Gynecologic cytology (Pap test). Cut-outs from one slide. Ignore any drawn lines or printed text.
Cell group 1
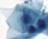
{"finding": "LSIL", "category": "epithelial cell abnormality, squamous"}
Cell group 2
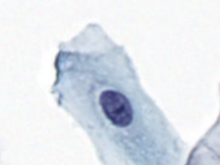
{"finding": "intermediate squamous cell(s)", "category": "normal cellular component"}
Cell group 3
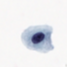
{"finding": "ASC-US", "category": "epithelial cell abnormality, squamous"}
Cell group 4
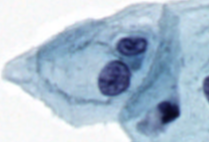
{"finding": "ASC-US", "category": "epithelial cell abnormality, squamous"}